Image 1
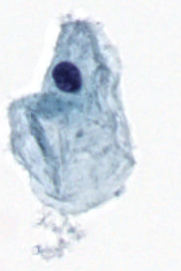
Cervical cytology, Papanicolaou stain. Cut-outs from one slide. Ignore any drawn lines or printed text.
Finding: superficial squamous cell(s)
Category: normal cellular component
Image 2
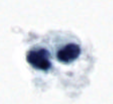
Finding: ASC-H
Category: epithelial cell abnormality, squamous
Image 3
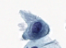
Finding: low-grade squamous intraepithelial lesion (LSIL)
Category: epithelial cell abnormality, squamous